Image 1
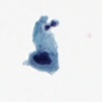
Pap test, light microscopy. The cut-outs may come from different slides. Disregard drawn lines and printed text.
{"finding": "ASC-H", "category": "epithelial cell abnormality, squamous"}
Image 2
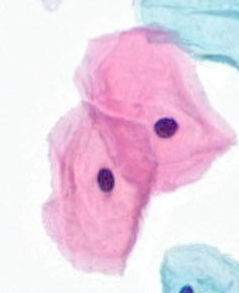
{"finding": "superficial squamous cell(s)", "category": "normal cellular component"}
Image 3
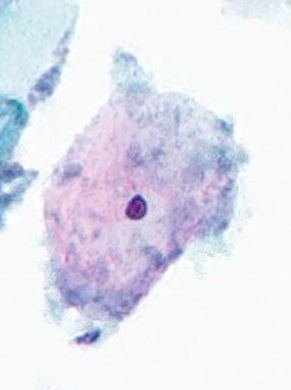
{"finding": "Gardnerella vaginalis", "category": "organism"}
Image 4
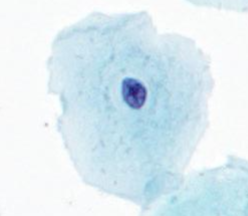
{"finding": "intermediate squamous cell(s)", "category": "normal cellular component"}
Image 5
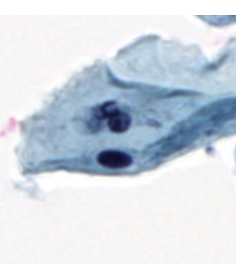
{"finding": "superficial squamous cell(s)", "category": "normal cellular component"}